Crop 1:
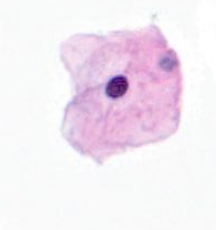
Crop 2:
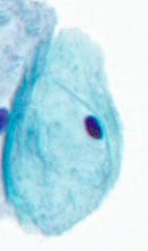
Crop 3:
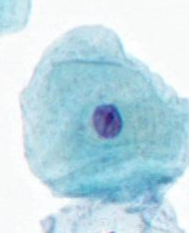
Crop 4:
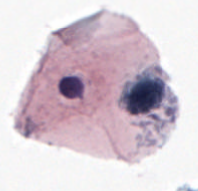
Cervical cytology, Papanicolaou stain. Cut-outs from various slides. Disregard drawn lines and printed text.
Crop 1: superficial squamous cell(s)
Crop 2: intermediate squamous cell(s)
Crop 3: intermediate squamous cell(s)
Crop 4: superficial squamous cell(s)